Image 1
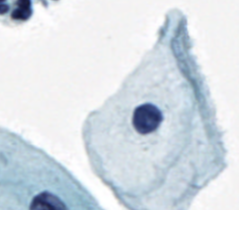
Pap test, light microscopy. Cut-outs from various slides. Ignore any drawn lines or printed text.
Seen here: intermediate squamous cell(s) (category: normal cellular component).
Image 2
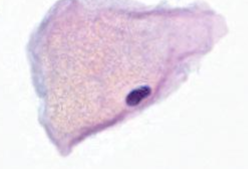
Superficial squamous cell(s). Category: normal cellular component.